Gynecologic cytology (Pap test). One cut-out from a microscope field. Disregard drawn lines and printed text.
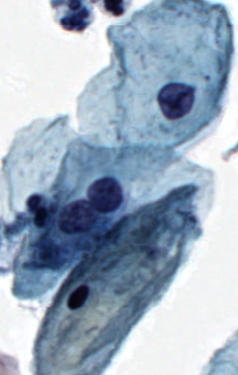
Interpretation: intermediate squamous cell(s).